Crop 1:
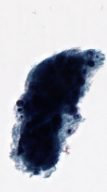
Gynecologic cytology (Pap test).
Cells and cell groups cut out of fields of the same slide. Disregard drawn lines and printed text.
Finding: atypical glandular cells, favor neoplastic (AGC-FN)
Category: epithelial cell abnormality, glandular
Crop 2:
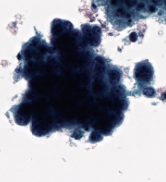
Finding: adenocarcinoma, NOS
Category: epithelial cell abnormality, glandular
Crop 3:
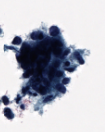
Finding: atypical glandular cells, favor neoplastic (AGC-FN)
Category: epithelial cell abnormality, glandular
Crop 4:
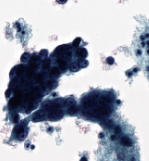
Finding: atypical glandular cells, favor neoplastic (AGC-FN)
Category: epithelial cell abnormality, glandular
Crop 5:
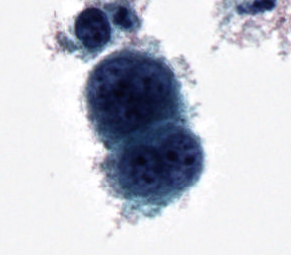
Finding: adenocarcinoma, NOS
Category: epithelial cell abnormality, glandular